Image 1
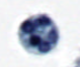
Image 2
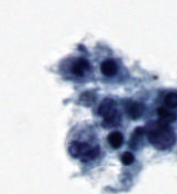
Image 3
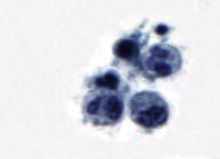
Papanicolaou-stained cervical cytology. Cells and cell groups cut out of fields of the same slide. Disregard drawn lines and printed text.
Image 1: neutrophil(s)
Image 2: neutrophil(s)
Image 3: neutrophil(s)